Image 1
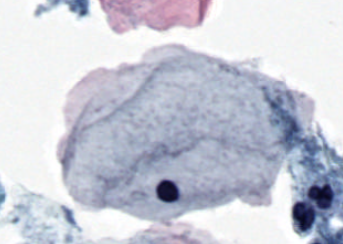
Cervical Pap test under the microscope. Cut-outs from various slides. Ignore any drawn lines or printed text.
Finding: superficial squamous cell(s)
Category: normal cellular component
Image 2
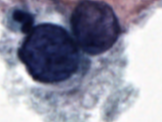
Finding: endometrial cells
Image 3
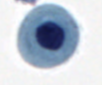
Finding: parabasal cell(s)
Category: normal cellular component
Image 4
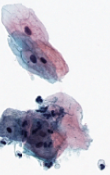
Finding: superficial squamous cell(s)
Category: normal cellular component
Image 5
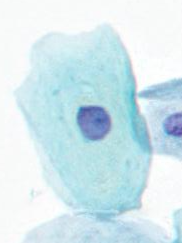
Finding: intermediate squamous cell(s)
Category: normal cellular component
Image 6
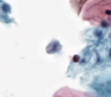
Finding: Trichomonas vaginalis
Category: organism
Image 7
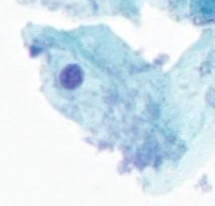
Finding: Gardnerella vaginalis
Category: organism
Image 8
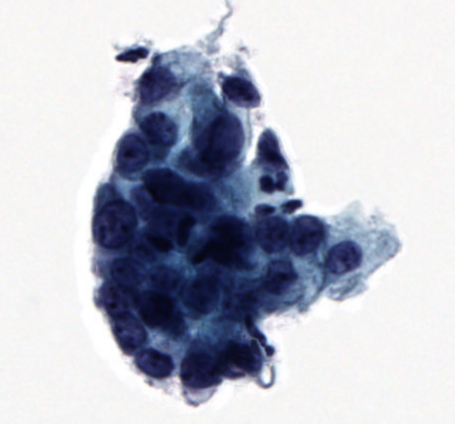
Finding: endocervical cells with repair
Category: non-neoplastic finding